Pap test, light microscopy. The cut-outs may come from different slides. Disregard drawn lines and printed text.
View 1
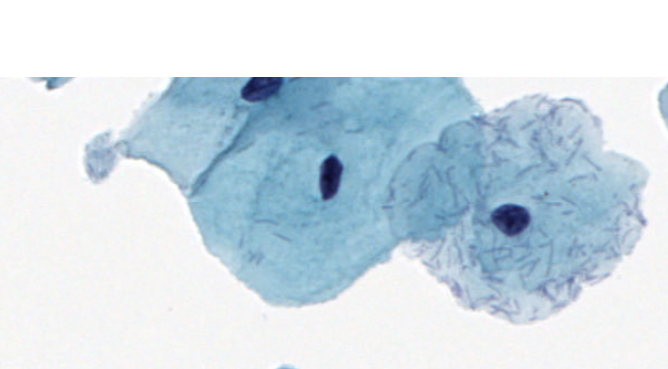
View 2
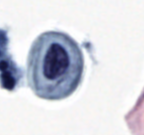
View 1: intermediate squamous cell(s)
View 2: parabasal cell(s)